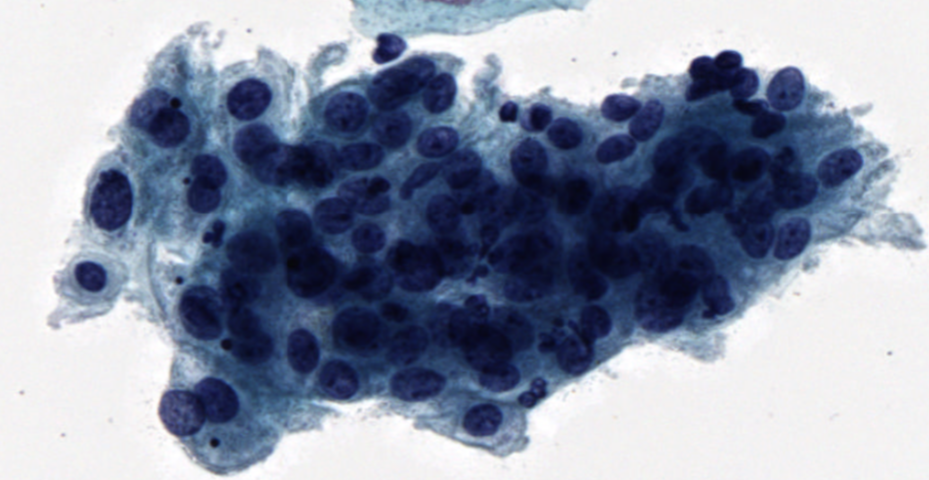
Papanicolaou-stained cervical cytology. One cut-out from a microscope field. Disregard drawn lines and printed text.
{"finding": "HSIL", "category": "epithelial cell abnormality, squamous"}